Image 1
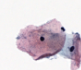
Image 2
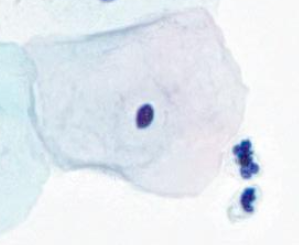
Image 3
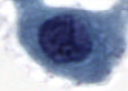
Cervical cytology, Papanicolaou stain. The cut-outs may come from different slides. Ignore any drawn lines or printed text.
Image 1: superficial squamous cell(s)
Image 2: superficial squamous cell(s)
Image 3: LSIL